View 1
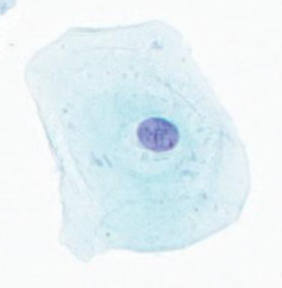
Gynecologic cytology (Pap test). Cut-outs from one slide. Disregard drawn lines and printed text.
{"finding": "intermediate squamous cell(s)", "category": "normal cellular component"}
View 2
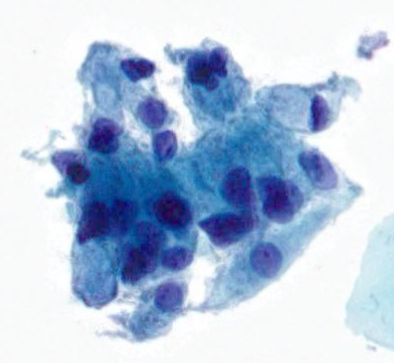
{"finding": "endocervical cell(s)", "category": "normal cellular component"}
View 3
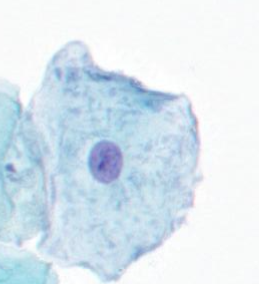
{"finding": "intermediate squamous cell(s)", "category": "normal cellular component"}